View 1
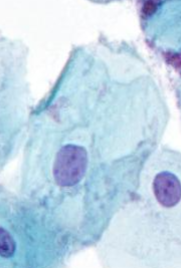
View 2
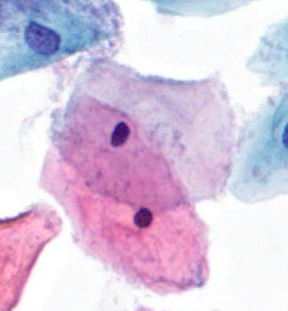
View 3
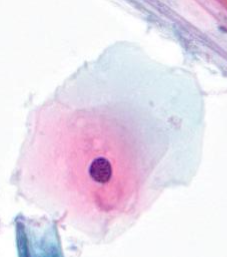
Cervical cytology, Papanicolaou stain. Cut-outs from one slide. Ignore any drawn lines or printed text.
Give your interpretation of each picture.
View 1: atypical squamous cells of undetermined significance (ASC-US)
View 2: superficial squamous cell(s)
View 3: superficial squamous cell(s)